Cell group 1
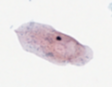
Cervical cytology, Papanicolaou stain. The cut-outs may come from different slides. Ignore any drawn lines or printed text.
Superficial squamous cell(s).
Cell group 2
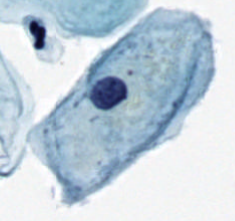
Intermediate squamous cell(s).
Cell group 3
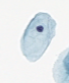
The finding here is intermediate squamous cell(s).
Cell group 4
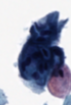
Interpretation: Gardnerella vaginalis (shift in flora suggestive of bacterial vaginosis).
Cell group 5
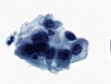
Seen here: LSIL (category: epithelial cell abnormality, squamous).